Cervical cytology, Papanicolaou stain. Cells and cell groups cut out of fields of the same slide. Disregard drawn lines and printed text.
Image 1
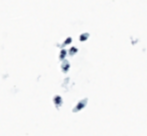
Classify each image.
This shows neutrophil(s).
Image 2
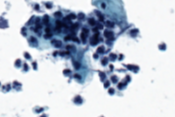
Interpretation: neutrophil(s).
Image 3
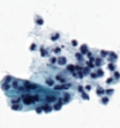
The finding here is neutrophil(s).